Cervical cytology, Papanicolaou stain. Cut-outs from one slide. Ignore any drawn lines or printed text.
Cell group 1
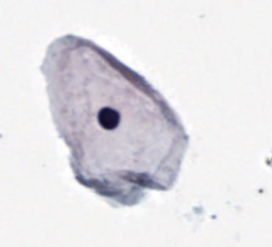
Superficial squamous cell(s). Category: normal cellular component.
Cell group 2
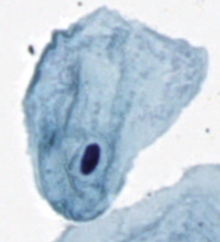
Read as superficial squamous cell(s).